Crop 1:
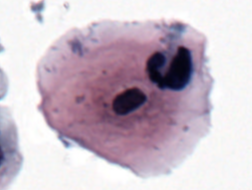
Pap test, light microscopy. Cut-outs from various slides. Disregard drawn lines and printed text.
Finding: superficial squamous cell(s)
Category: normal cellular component
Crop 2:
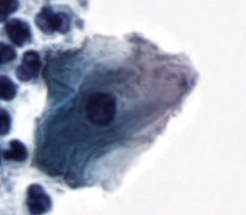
Finding: superficial squamous cell(s)
Category: normal cellular component
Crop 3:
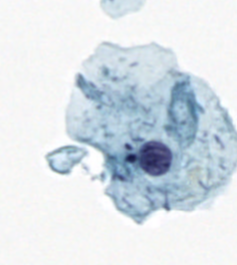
Finding: intermediate squamous cell(s)
Category: normal cellular component
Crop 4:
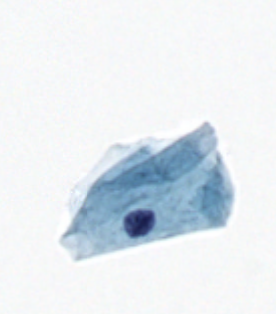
Finding: intermediate squamous cell(s)
Category: normal cellular component